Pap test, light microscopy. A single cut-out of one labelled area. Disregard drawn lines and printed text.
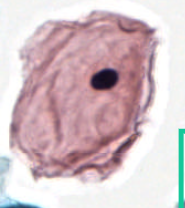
This shows superficial squamous cell(s).